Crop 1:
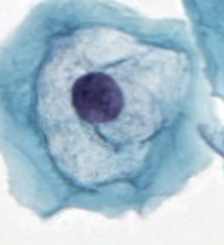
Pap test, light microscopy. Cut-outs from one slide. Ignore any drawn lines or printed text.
LSIL.
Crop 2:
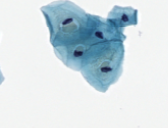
The finding here is superficial squamous cell(s).
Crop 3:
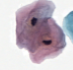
The finding here is superficial squamous cell(s).
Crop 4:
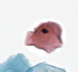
Superficial squamous cell(s).
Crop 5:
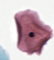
The finding here is superficial squamous cell(s).
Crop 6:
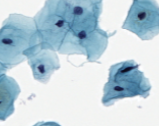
Read as intermediate squamous cell(s).
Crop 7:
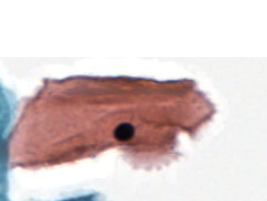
The finding here is superficial squamous cell(s).
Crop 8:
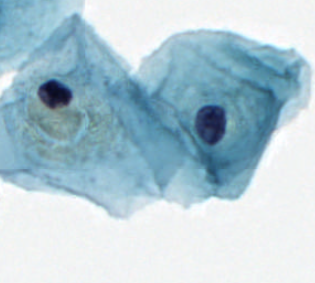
Interpretation: intermediate squamous cell(s).